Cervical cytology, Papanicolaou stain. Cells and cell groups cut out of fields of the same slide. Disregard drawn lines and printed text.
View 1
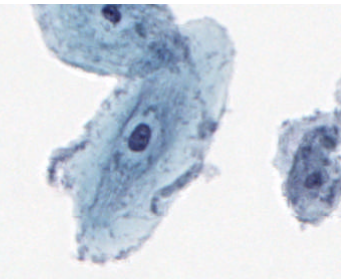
Read as squamous cell(s) with a perinuclear halo.
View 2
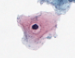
Read as squamous cell(s) with a perinuclear halo.
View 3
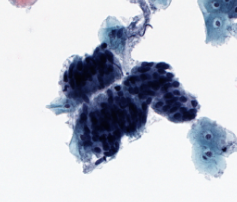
The finding here is endocervical cell(s).
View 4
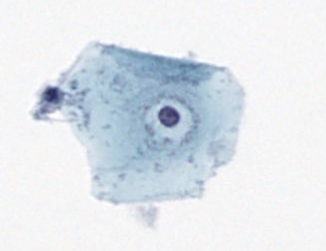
The finding here is squamous cell(s) with a perinuclear halo.
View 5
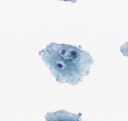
Read as squamous cell(s) with a perinuclear halo.
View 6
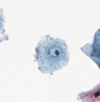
This shows squamous cell(s) with a perinuclear halo.